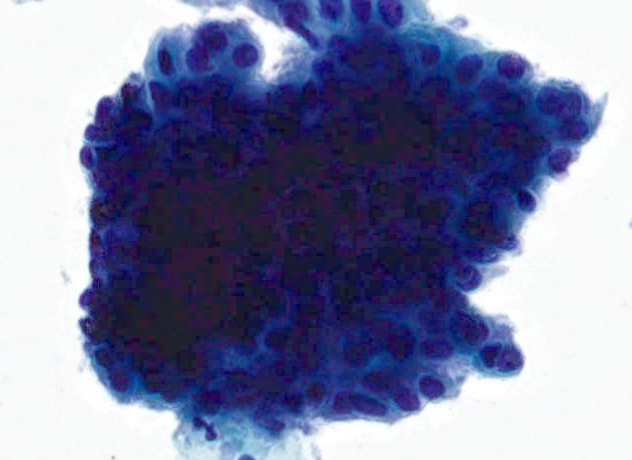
Gynecologic cytology (Pap test).
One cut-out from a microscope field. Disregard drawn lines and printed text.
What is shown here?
This shows endocervical glandular cell(s).